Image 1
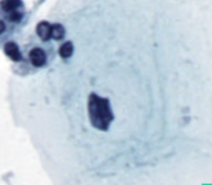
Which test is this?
Papanicolaou-stained cervical cytology.
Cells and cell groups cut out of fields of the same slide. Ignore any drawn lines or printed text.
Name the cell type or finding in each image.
This shows intermediate squamous cell(s).
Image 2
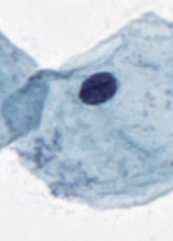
Interpretation: intermediate squamous cell(s).
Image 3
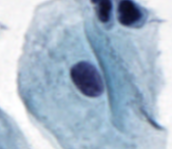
The finding here is intermediate squamous cell(s).
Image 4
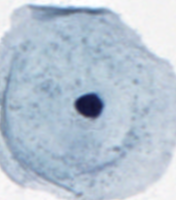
This shows superficial squamous cell(s).